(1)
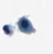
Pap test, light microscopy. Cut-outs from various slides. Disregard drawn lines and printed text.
{"finding": "basal cell(s)", "category": "normal cellular component"}
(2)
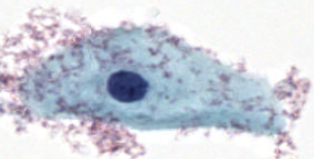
{"finding": "intermediate squamous cell(s)", "category": "normal cellular component"}
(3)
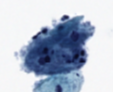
{"finding": "Gardnerella vaginalis", "category": "organism"}
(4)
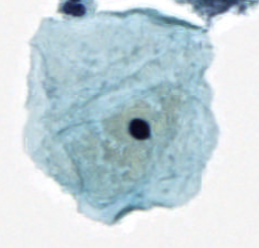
{"finding": "intermediate squamous cell(s)", "category": "normal cellular component"}
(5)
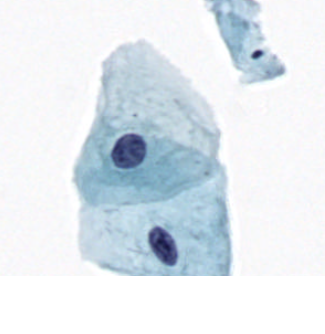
{"finding": "intermediate squamous cell(s)", "category": "normal cellular component"}
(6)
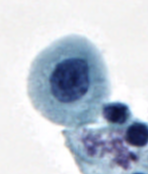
{"finding": "parabasal cell(s)", "category": "normal cellular component"}